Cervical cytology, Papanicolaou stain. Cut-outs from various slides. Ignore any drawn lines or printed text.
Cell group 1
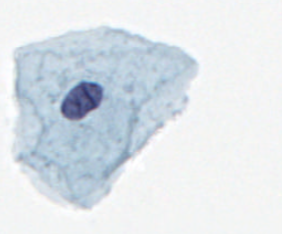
Read as intermediate squamous cell(s).
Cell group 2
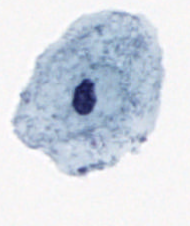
Interpretation: superficial squamous cell(s).
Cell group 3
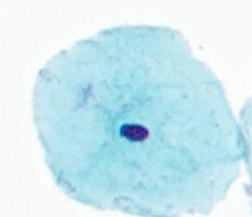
Superficial squamous cell(s).
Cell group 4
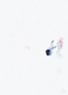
Read as neutrophil(s).